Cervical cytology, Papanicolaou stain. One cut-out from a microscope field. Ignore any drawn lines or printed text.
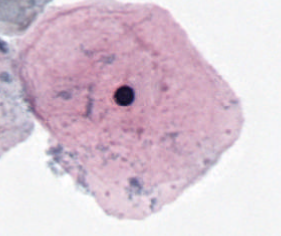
Finding: superficial squamous cell(s)
Category: normal cellular component